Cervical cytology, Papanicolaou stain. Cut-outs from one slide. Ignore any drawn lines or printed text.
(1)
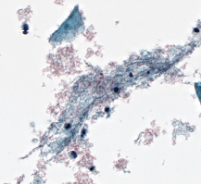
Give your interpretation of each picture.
Candida spp. Category: organism.
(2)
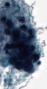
Interpretation: atypical glandular cells, NOS.
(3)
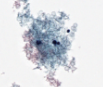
Read as Candida spp.
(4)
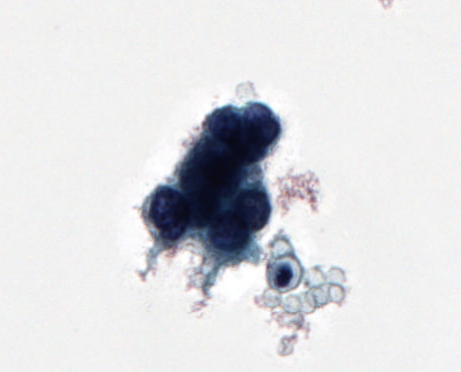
Seen here: atypical glandular cells, NOS (category: epithelial cell abnormality, glandular).
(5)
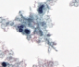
Read as Candida spp.